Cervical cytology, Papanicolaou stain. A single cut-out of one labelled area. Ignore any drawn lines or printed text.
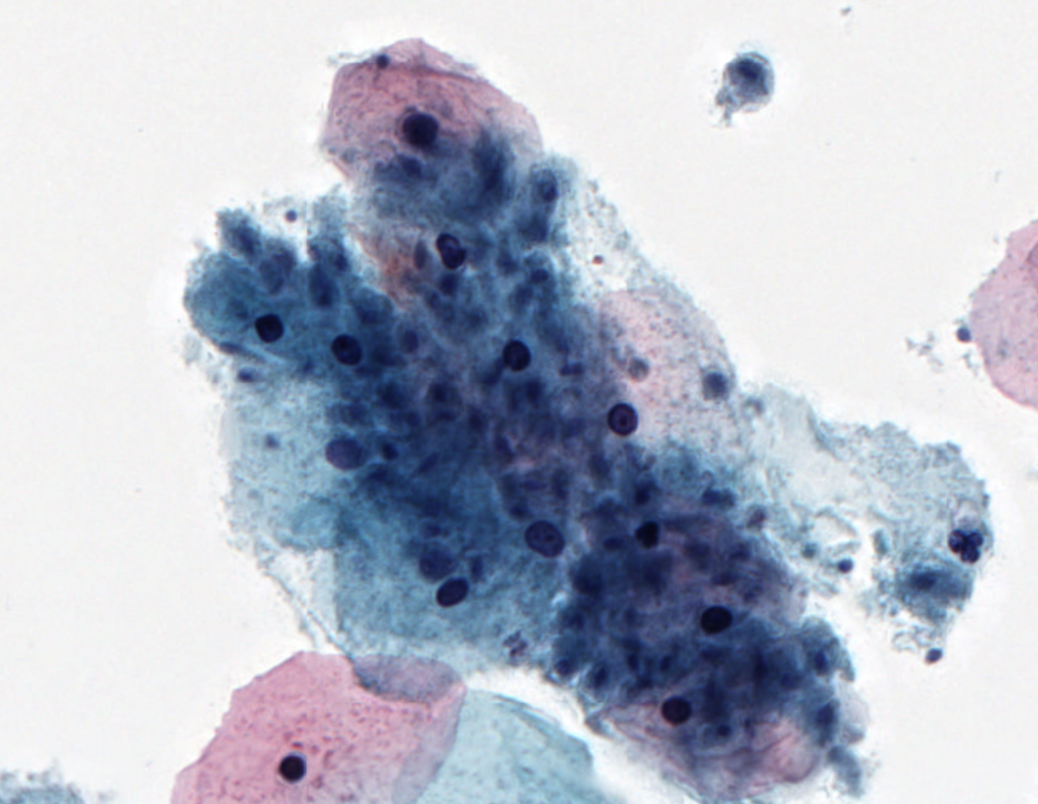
Trichomonas vaginalis.